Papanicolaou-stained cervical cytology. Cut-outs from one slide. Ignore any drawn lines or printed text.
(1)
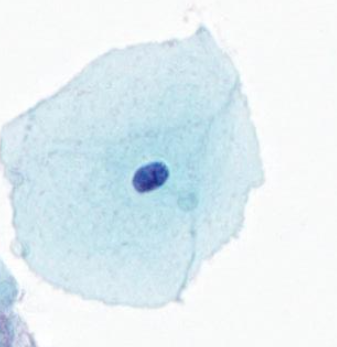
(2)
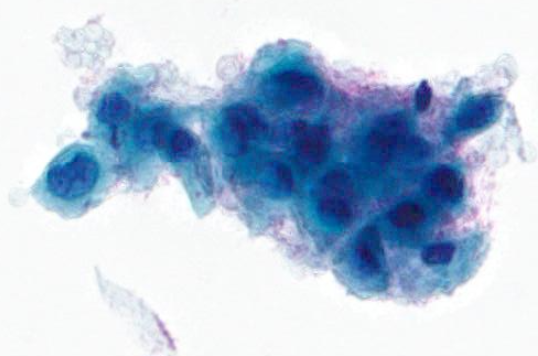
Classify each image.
Image 1: intermediate squamous cell(s)
Image 2: squamous metaplasia